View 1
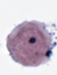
Papanicolaou-stained cervical cytology.
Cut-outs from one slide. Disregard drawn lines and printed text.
{"finding": "superficial squamous cell(s)", "category": "normal cellular component"}
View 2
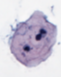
{"finding": "superficial squamous cell(s)", "category": "normal cellular component"}
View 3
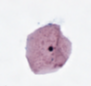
{"finding": "superficial squamous cell(s)", "category": "normal cellular component"}
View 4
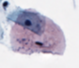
{"finding": "superficial squamous cell(s)", "category": "normal cellular component"}
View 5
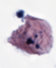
{"finding": "superficial squamous cell(s)", "category": "normal cellular component"}